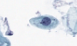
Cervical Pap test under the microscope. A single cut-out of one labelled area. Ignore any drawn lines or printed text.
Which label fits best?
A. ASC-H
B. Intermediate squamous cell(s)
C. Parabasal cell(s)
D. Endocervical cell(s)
C. Parabasal cell(s)